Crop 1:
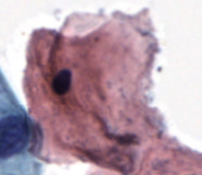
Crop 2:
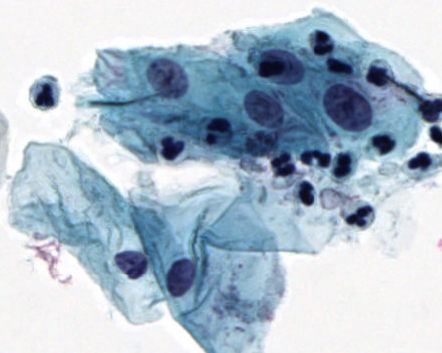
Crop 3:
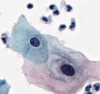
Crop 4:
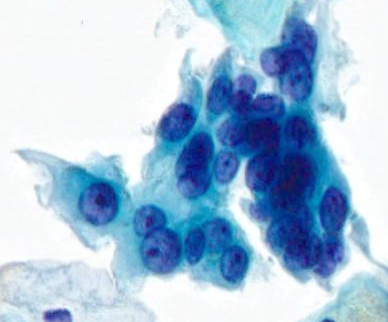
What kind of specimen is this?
Gynecologic cytology (Pap test).
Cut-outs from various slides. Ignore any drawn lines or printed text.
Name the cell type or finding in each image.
Crop 1: superficial squamous cell(s)
Crop 2: intermediate squamous cell(s)
Crop 3: atypical squamous cells of undetermined significance (ASC-US)
Crop 4: squamous metaplasia